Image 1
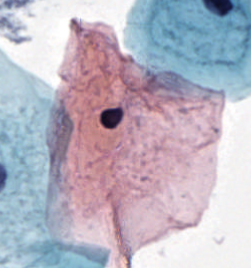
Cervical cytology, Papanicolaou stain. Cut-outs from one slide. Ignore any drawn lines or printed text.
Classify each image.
Read as superficial squamous cell(s).
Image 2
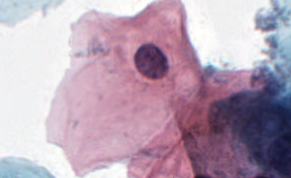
This shows intermediate squamous cell(s).
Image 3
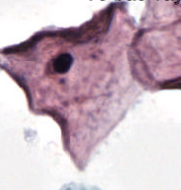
Superficial squamous cell(s). Category: normal cellular component.